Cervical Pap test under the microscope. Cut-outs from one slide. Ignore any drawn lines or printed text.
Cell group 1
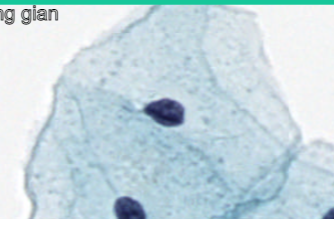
Finding: intermediate squamous cell(s)
Category: normal cellular component
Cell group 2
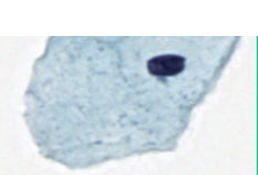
Finding: intermediate squamous cell(s)
Category: normal cellular component
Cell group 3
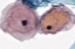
Finding: superficial squamous cell(s)
Category: normal cellular component
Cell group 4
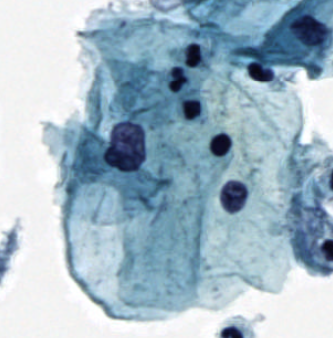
Finding: ASC-US
Category: epithelial cell abnormality, squamous
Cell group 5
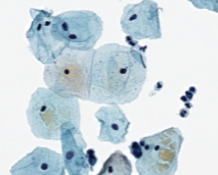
Finding: intermediate squamous cell(s)
Category: normal cellular component